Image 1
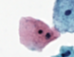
Papanicolaou-stained cervical cytology.
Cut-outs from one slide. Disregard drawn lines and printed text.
Superficial squamous cell(s).
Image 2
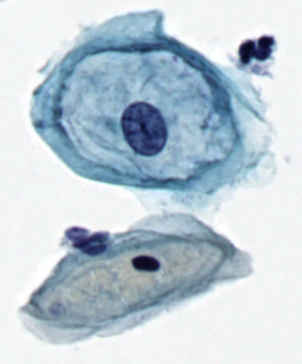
Intermediate squamous cell(s).
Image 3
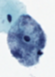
Seen here: Gardnerella vaginalis (shift in flora suggestive of bacterial vaginosis) (category: organism).
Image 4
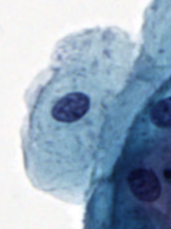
This shows intermediate squamous cell(s).